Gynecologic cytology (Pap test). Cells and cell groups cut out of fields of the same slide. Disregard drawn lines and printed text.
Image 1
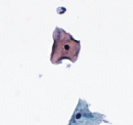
Finding: superficial squamous cell(s)
Category: normal cellular component
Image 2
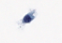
Finding: neutrophil(s)
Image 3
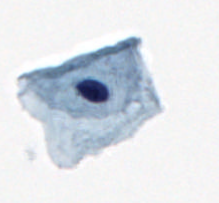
Finding: intermediate squamous cell(s)
Category: normal cellular component
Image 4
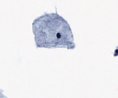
Finding: Gardnerella vaginalis (shift in flora suggestive of bacterial vaginosis)
Category: organism